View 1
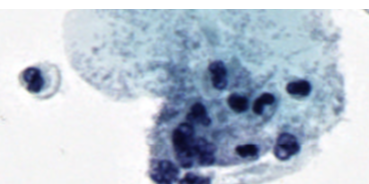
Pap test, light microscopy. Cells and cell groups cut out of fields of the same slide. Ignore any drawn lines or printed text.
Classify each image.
The finding here is superficial squamous cell(s).
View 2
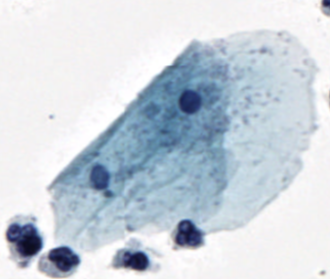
Read as superficial squamous cell(s).
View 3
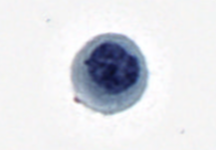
HSIL. Category: epithelial cell abnormality, squamous.
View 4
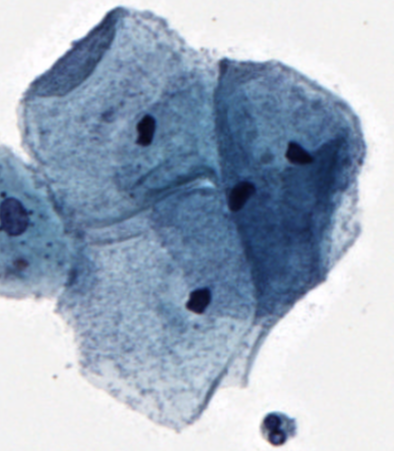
Superficial squamous cell(s).